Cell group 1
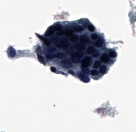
Papanicolaou-stained cervical cytology.
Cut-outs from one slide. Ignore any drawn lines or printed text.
Seen here: HSIL (category: epithelial cell abnormality, squamous).
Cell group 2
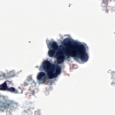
HSIL. Category: epithelial cell abnormality, squamous.
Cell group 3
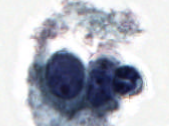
HSIL. Category: epithelial cell abnormality, squamous.
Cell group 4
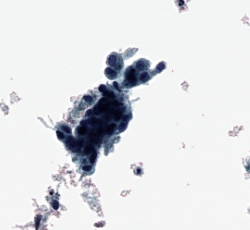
Interpretation: HSIL.
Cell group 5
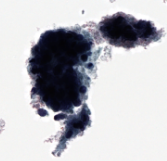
HSIL.